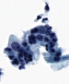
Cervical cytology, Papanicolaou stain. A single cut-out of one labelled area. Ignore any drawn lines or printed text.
The finding here is HSIL.